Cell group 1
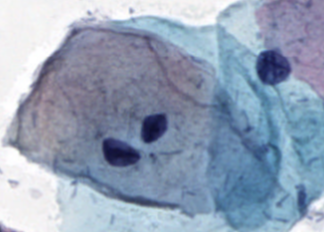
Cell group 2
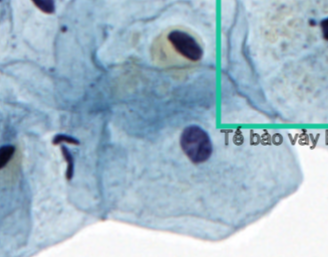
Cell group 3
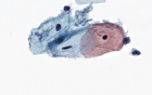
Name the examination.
Pap test, light microscopy.
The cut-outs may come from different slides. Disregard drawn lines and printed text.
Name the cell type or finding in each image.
Cell group 1: intermediate squamous cell(s)
Cell group 2: intermediate squamous cell(s)
Cell group 3: superficial squamous cell(s)